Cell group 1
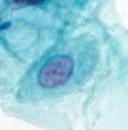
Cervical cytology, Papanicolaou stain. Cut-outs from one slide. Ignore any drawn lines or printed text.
Read as squamous metaplasia.
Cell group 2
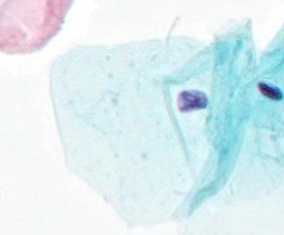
Intermediate squamous cell(s).
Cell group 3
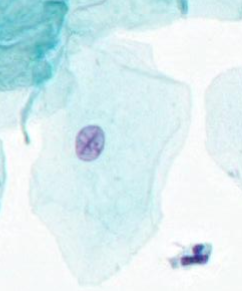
The finding here is intermediate squamous cell(s).